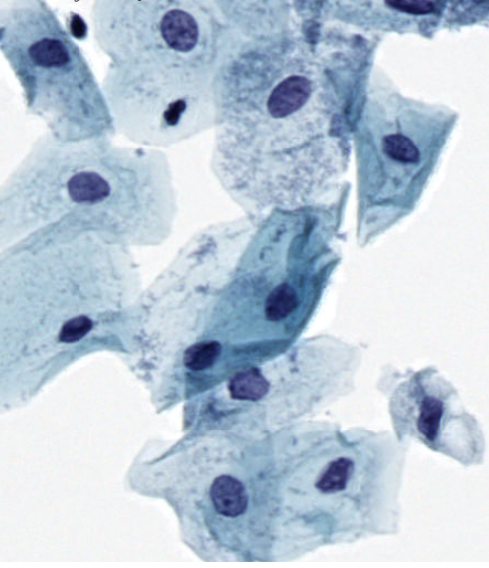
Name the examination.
Gynecologic cytology (Pap test).
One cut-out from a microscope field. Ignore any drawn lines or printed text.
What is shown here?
Read as intermediate squamous cell(s).